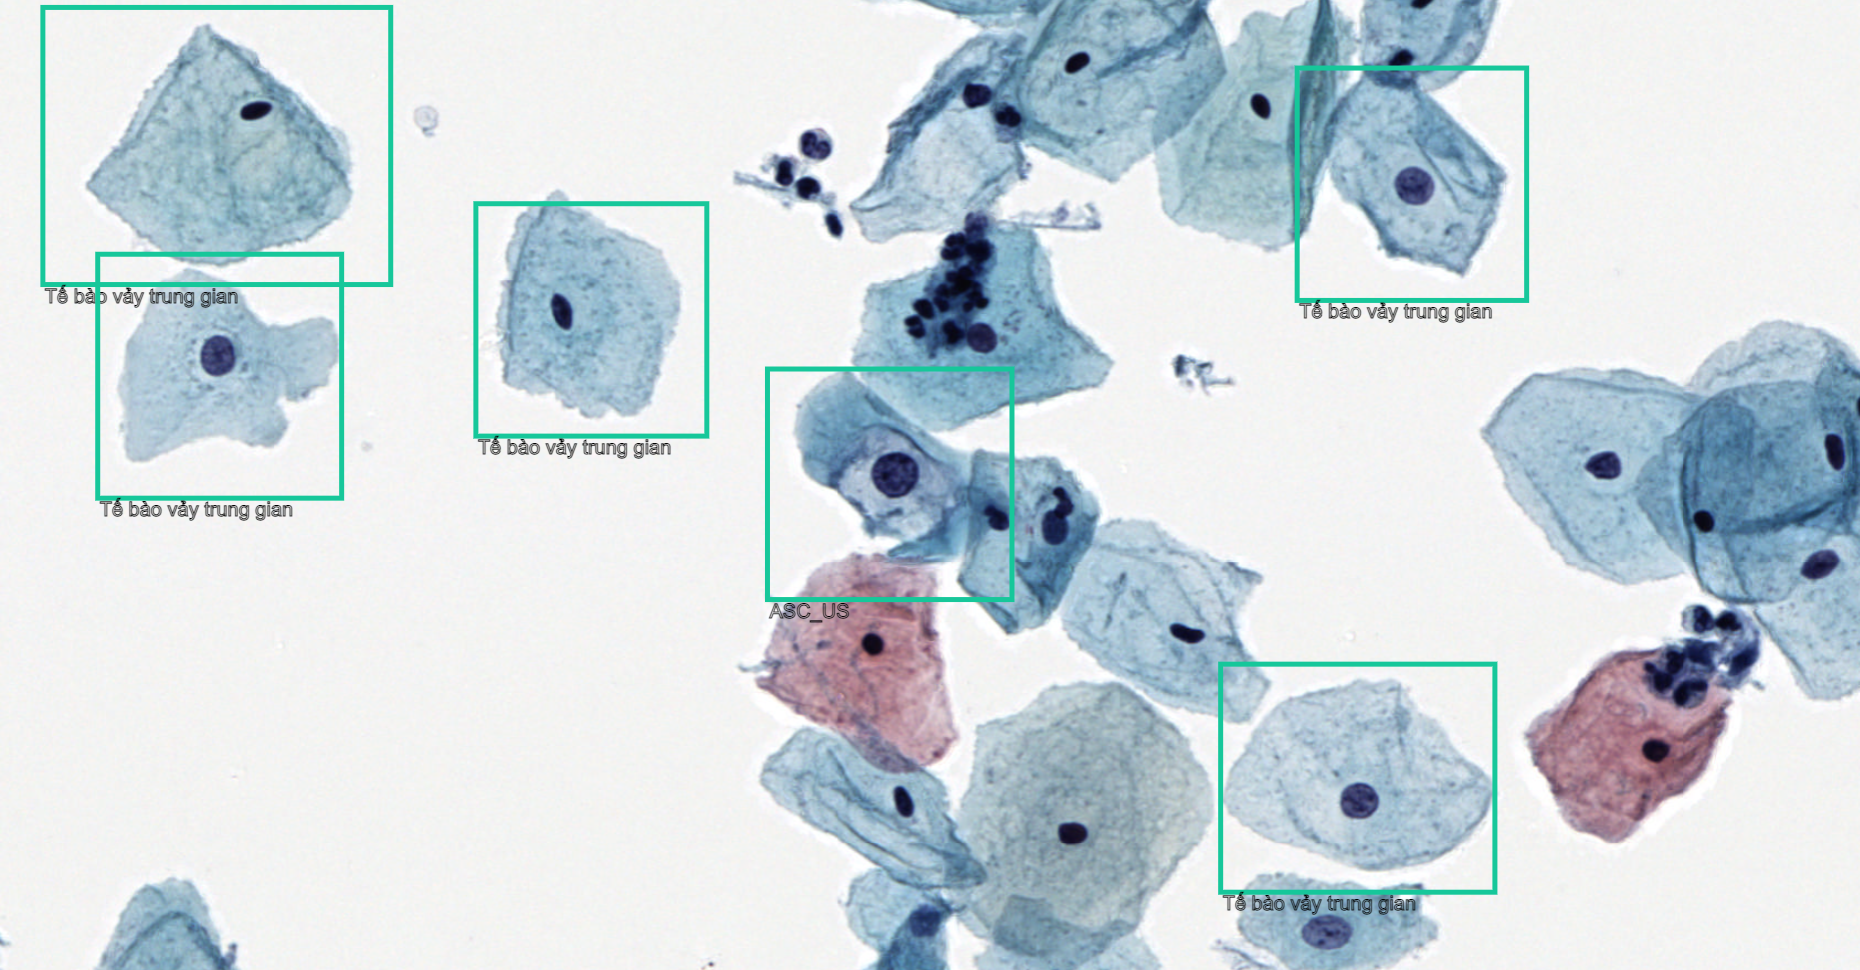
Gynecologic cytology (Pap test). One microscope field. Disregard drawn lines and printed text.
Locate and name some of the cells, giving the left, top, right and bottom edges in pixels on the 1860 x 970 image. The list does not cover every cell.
1. Intermediate squamous cell(s): left=43, top=7, right=391, bottom=285
2. Intermediate squamous cell(s): left=98, top=254, right=342, bottom=498
3. Intermediate squamous cell(s): left=476, top=204, right=707, bottom=436
4. LSIL: left=767, top=369, right=1012, bottom=600
5. Intermediate squamous cell(s): left=1221, top=664, right=1495, bottom=892
6. Intermediate squamous cell(s): left=1297, top=68, right=1527, bottom=300
7. Intermediate squamous cell(s): left=1452, top=338, right=1807, bottom=606